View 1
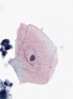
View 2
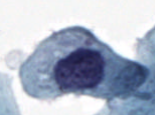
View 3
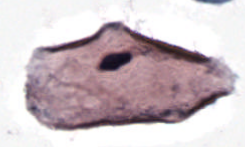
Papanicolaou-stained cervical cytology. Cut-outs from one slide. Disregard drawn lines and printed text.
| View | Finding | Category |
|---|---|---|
| 1 | superficial squamous cell(s) | normal cellular component |
| 2 | low-grade squamous intraepithelial lesion (LSIL) | epithelial cell abnormality, squamous |
| 3 | superficial squamous cell(s) | normal cellular component |